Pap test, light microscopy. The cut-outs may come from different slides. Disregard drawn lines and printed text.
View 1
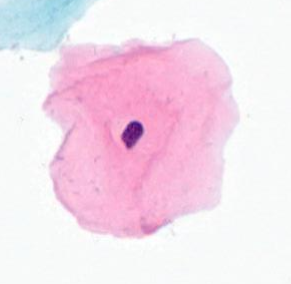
Finding: superficial squamous cell(s)
Category: normal cellular component
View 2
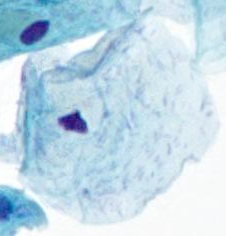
Finding: ASC-US
Category: epithelial cell abnormality, squamous
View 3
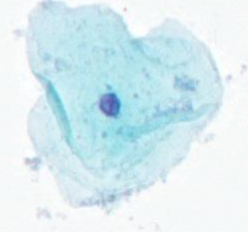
Finding: intermediate squamous cell(s)
Category: normal cellular component
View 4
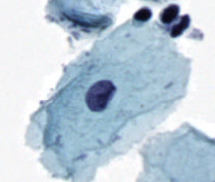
Finding: intermediate squamous cell(s)
Category: normal cellular component